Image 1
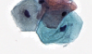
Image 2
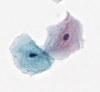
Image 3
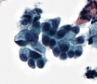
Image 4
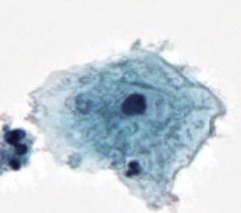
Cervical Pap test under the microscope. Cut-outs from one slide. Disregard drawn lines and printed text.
{"image_1": "superficial squamous cell(s)", "image_2": "superficial squamous cell(s)", "image_3": "endocervical cell(s)", "image_4": "superficial squamous cell(s)"}